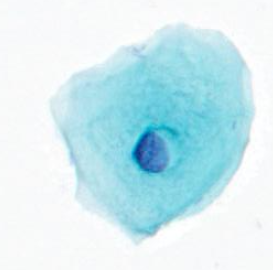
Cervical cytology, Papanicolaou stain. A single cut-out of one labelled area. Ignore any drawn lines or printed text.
{"finding": "intermediate squamous cell(s)", "category": "normal cellular component"}